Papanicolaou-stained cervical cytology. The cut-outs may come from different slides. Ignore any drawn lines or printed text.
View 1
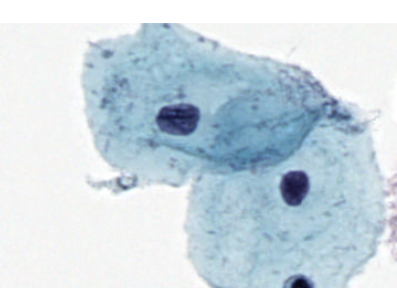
Intermediate squamous cell(s).
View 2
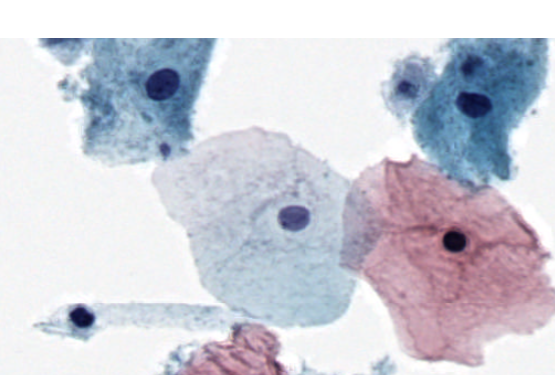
Seen here: shift in flora suggestive of bacterial vaginosis (category: organism).
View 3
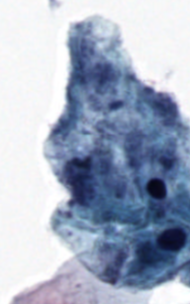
Shift in flora suggestive of bacterial vaginosis.
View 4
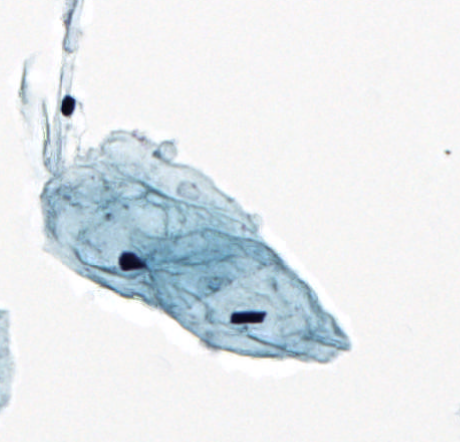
Read as intermediate squamous cell(s).
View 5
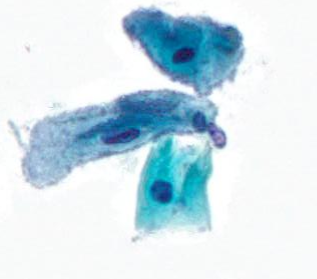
Shift in flora suggestive of bacterial vaginosis. Category: organism.
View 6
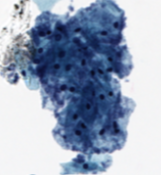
The finding here is shift in flora suggestive of bacterial vaginosis.